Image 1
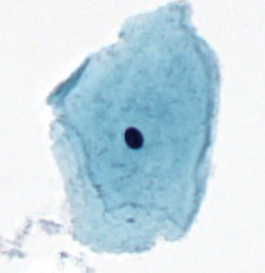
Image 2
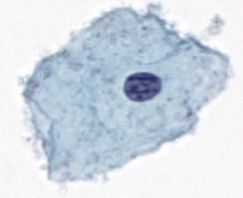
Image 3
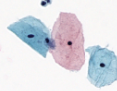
Pap test, light microscopy.
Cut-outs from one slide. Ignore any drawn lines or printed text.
Image 1: superficial squamous cell(s)
Image 2: intermediate squamous cell(s)
Image 3: superficial squamous cell(s)